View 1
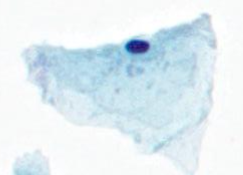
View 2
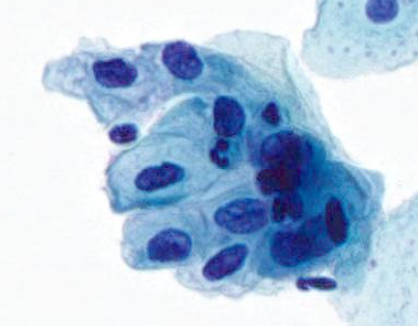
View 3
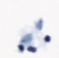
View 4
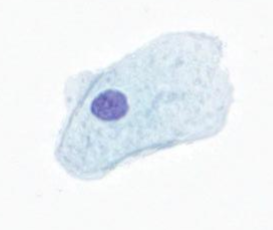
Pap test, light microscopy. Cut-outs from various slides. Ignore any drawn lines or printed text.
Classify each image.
View 1: intermediate squamous cell(s)
View 2: LSIL
View 3: Trichomonas vaginalis
View 4: intermediate squamous cell(s)